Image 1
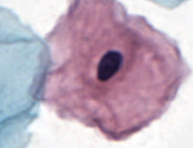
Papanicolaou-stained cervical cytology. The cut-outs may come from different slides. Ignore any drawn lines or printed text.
This shows superficial squamous cell(s).
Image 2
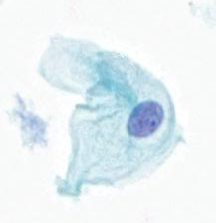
Intermediate squamous cell(s).
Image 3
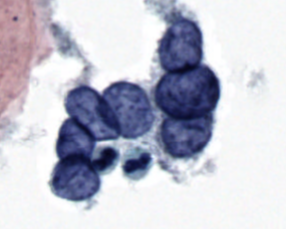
The finding here is endometrial cells.
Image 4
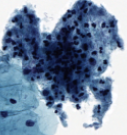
The finding here is polymorphonuclear neutrophil(s).
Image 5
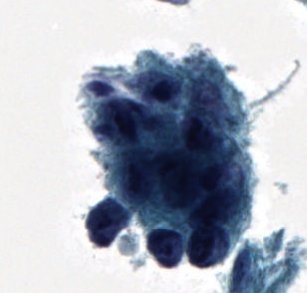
The finding here is high-grade squamous intraepithelial lesion (HSIL).